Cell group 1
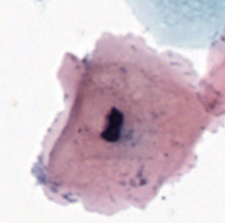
Cervical Pap test under the microscope.
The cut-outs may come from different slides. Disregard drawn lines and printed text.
Seen here: superficial squamous cell(s) (category: normal cellular component).
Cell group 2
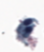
Seen here: endocervical glandular cell(s) (category: normal cellular component).